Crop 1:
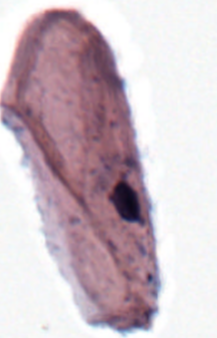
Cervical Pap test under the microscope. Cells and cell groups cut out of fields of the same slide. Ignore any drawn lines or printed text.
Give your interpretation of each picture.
Interpretation: superficial squamous cell(s).
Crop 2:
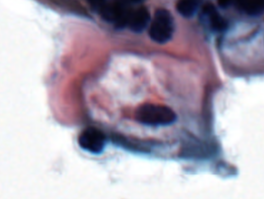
Seen here: low-grade squamous intraepithelial lesion (LSIL) (category: epithelial cell abnormality, squamous).
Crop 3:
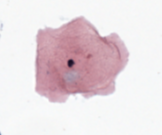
Seen here: superficial squamous cell(s) (category: normal cellular component).